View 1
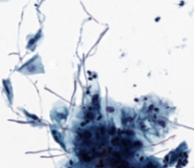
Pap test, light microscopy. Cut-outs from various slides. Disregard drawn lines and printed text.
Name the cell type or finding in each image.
Candida spp. Category: organism.
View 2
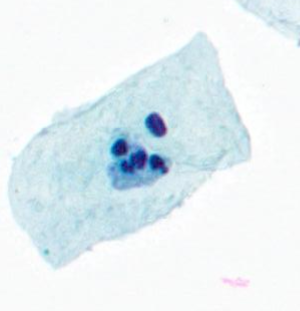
Interpretation: superficial squamous cell(s).